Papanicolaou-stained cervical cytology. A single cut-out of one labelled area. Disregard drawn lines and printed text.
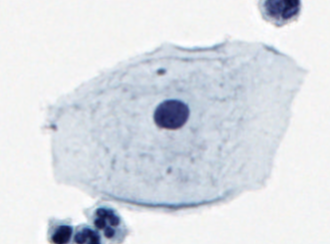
Interpretation: superficial squamous cell(s).